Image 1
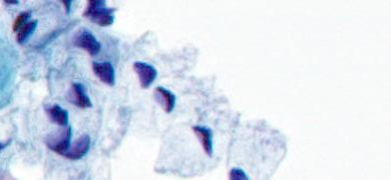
Gynecologic cytology (Pap test).
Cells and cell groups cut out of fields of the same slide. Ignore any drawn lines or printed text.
Seen here: endocervical cell(s) (category: normal cellular component).
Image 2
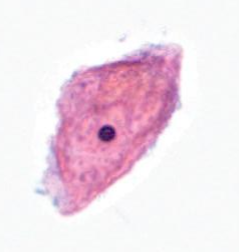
Interpretation: superficial squamous cell(s).
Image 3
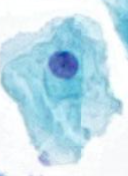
Read as intermediate squamous cell(s).
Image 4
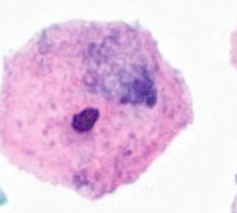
This shows superficial squamous cell(s).